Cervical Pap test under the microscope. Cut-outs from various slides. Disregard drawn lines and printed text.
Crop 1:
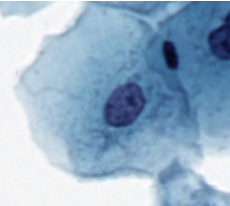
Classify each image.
Intermediate squamous cell(s). Category: normal cellular component.
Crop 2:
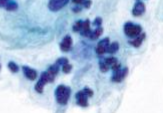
Read as polymorphonuclear neutrophil(s).
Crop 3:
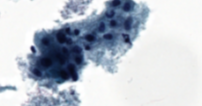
Interpretation: endocervical cell(s).
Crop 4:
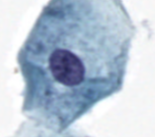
Intermediate squamous cell(s).
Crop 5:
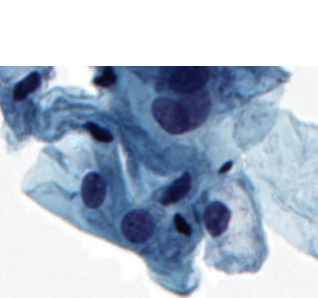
Seen here: ASC-US (category: epithelial cell abnormality, squamous).
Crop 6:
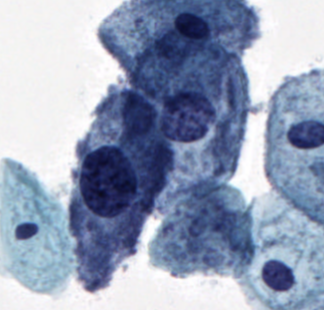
Low-grade squamous intraepithelial lesion (LSIL). Category: epithelial cell abnormality, squamous.